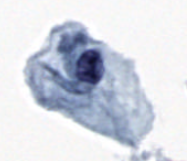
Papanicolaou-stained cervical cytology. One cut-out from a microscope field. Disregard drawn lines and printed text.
Intermediate squamous cell(s). Category: normal cellular component.